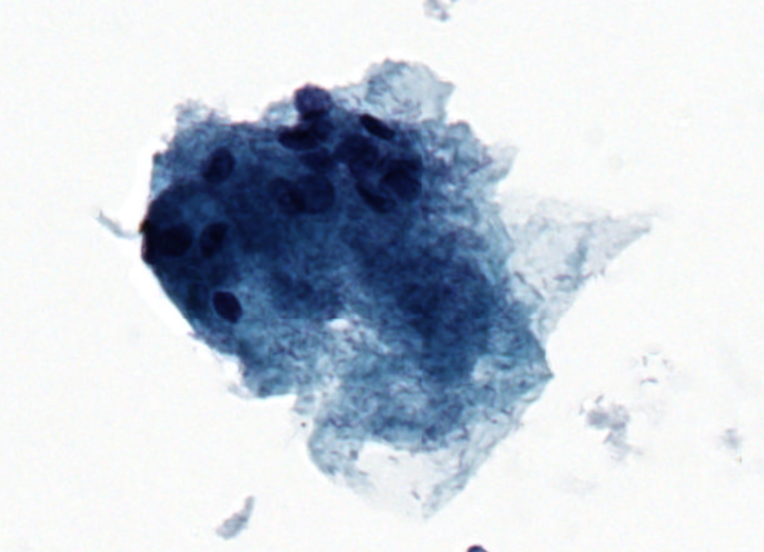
Gynecologic cytology (Pap test).
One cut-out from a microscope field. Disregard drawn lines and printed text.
Finding: Gardnerella vaginalis
Category: organism